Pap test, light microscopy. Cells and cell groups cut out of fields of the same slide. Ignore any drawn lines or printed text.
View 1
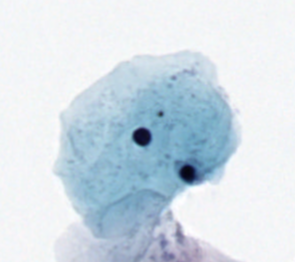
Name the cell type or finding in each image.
Seen here: superficial squamous cell(s) (category: normal cellular component).
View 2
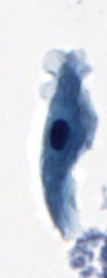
Read as squamous metaplasia.
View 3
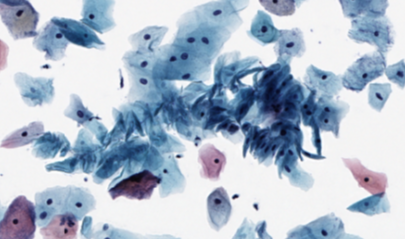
Seen here: fungal organisms morphologically consistent with Candida spp. (category: organism).
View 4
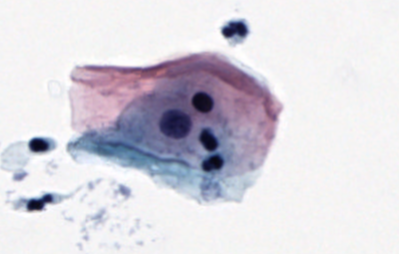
This shows superficial squamous cell(s).